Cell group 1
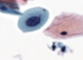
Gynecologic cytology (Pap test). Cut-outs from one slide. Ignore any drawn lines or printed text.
Finding: atypical squamous cells of undetermined significance (ASC-US)
Category: epithelial cell abnormality, squamous
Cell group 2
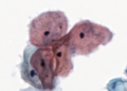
Finding: superficial squamous cell(s)
Category: normal cellular component
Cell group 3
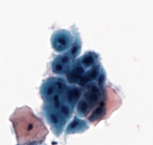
Finding: parabasal cell(s)
Category: normal cellular component
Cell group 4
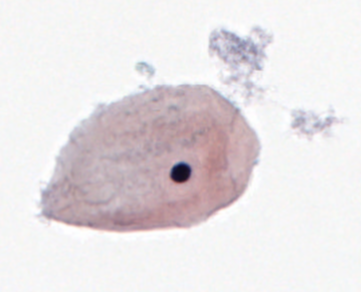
Finding: superficial squamous cell(s)
Category: normal cellular component
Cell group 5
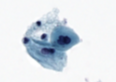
Finding: low-grade squamous intraepithelial lesion (LSIL)
Category: epithelial cell abnormality, squamous
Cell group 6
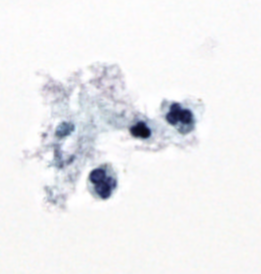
Finding: polymorphonuclear neutrophil(s)